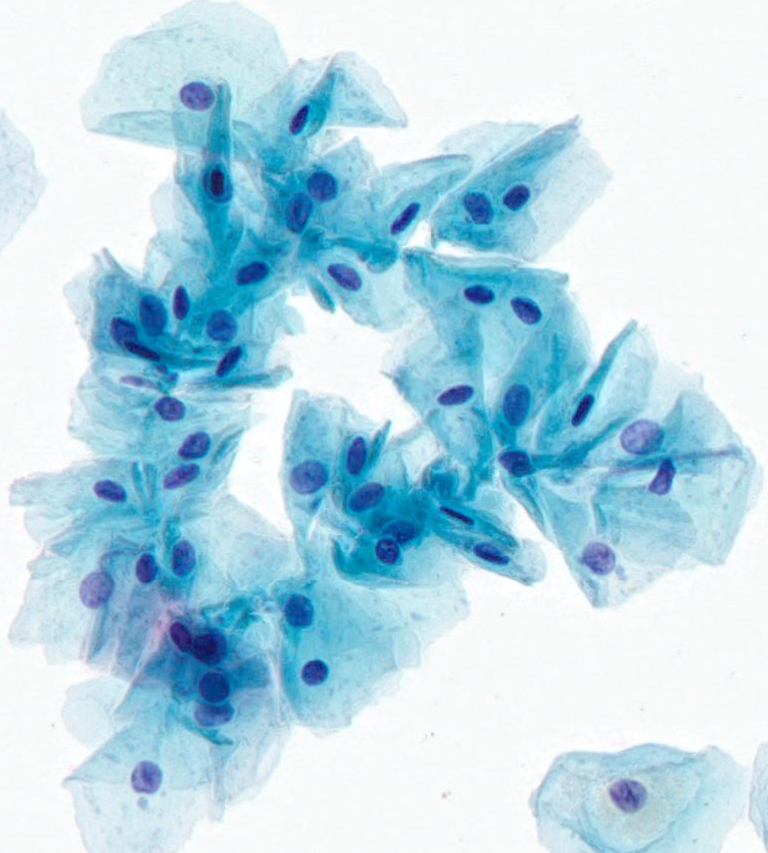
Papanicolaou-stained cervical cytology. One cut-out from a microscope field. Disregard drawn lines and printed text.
Seen here: fungal organisms morphologically consistent with Candida spp. (category: organism).